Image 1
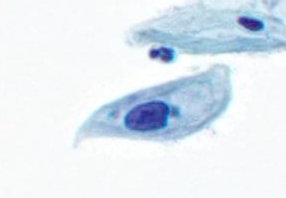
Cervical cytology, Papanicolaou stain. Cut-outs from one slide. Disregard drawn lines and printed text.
{"finding": "ASC-US", "category": "epithelial cell abnormality, squamous"}
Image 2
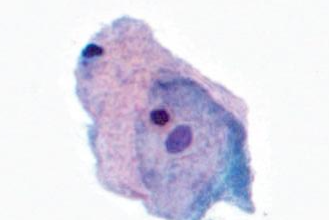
{"finding": "superficial squamous cell(s)", "category": "normal cellular component"}